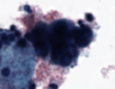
Pap test, light microscopy.
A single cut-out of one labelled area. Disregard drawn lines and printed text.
Interpretation: cell(s) infected with herpes simplex virus (HSV).